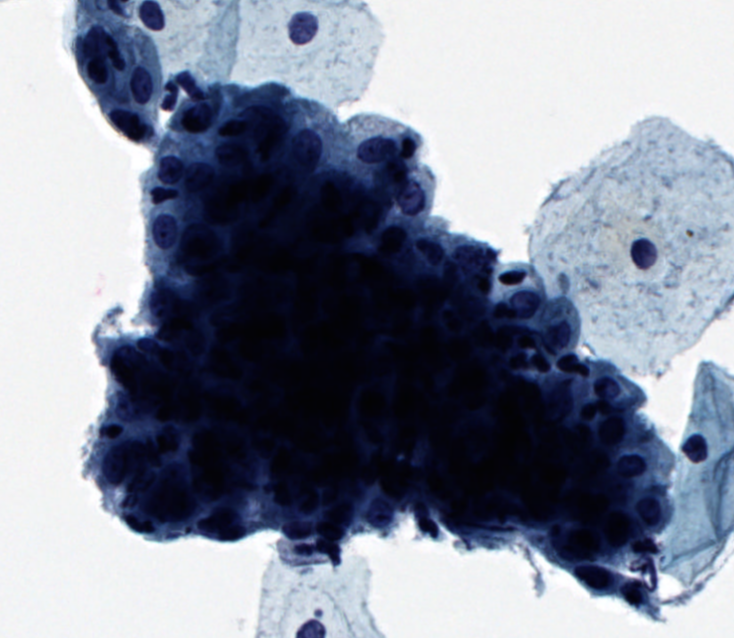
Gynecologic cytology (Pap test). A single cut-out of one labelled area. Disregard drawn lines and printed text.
Parabasal cell(s).